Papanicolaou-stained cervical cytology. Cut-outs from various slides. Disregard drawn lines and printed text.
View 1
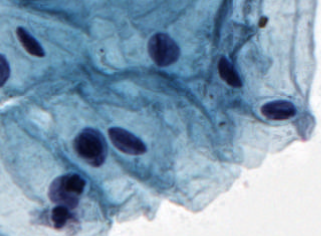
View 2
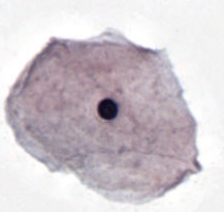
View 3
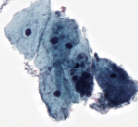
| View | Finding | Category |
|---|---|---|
| 1 | intermediate squamous cell(s) | normal cellular component |
| 2 | superficial squamous cell(s) | normal cellular component |
| 3 | Gardnerella vaginalis (shift in flora suggestive of bacterial vaginosis) | organism |